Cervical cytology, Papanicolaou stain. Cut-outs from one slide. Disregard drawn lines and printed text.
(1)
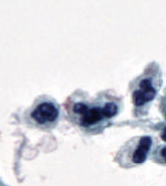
Interpretation: polymorphonuclear neutrophil(s).
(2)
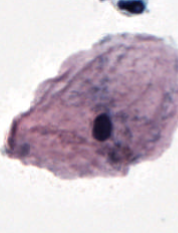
Read as superficial squamous cell(s).
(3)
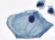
This shows intermediate squamous cell(s).
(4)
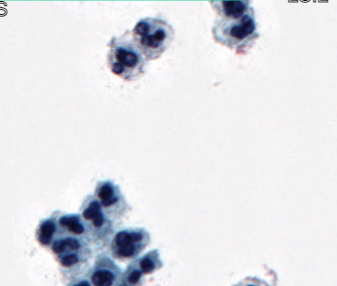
Polymorphonuclear neutrophil(s).
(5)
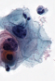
Atypical squamous cells of undetermined significance (ASC-US).
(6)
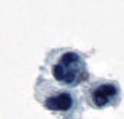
This shows polymorphonuclear neutrophil(s).
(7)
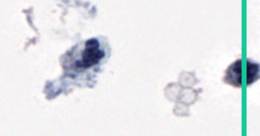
This shows polymorphonuclear neutrophil(s).
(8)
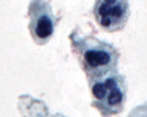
Interpretation: polymorphonuclear neutrophil(s).